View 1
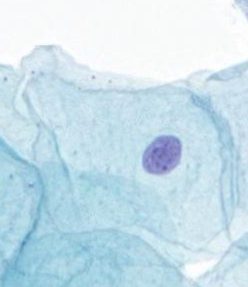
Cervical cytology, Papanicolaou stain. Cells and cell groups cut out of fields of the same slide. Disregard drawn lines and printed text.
Finding: intermediate squamous cell(s)
Category: normal cellular component
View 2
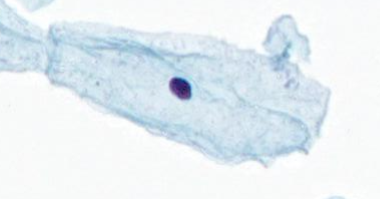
Finding: superficial squamous cell(s)
Category: normal cellular component
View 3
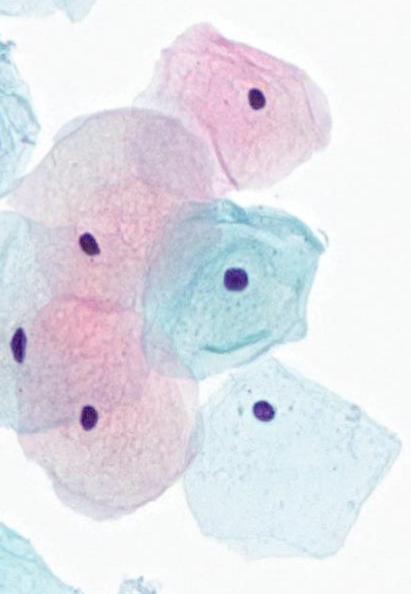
Finding: superficial squamous cell(s)
Category: normal cellular component
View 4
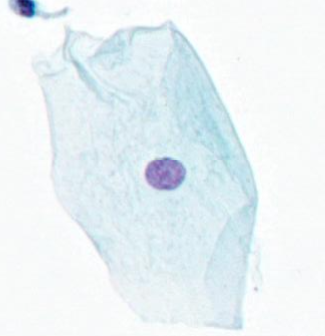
Finding: intermediate squamous cell(s)
Category: normal cellular component
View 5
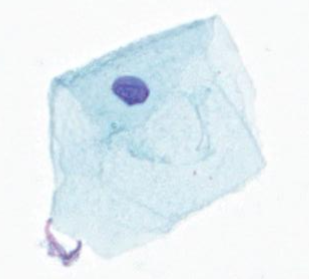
Finding: intermediate squamous cell(s)
Category: normal cellular component
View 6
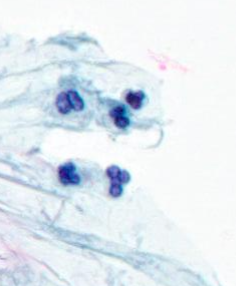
Finding: neutrophil(s)